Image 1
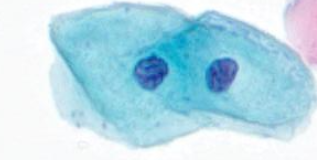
Gynecologic cytology (Pap test).
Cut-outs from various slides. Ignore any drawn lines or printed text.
The finding here is intermediate squamous cell(s).
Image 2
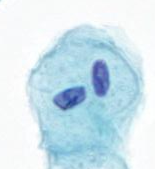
This shows intermediate squamous cell(s).
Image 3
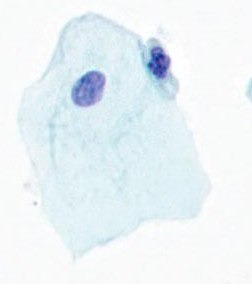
Intermediate squamous cell(s). Category: normal cellular component.
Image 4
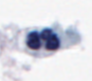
The finding here is neutrophil(s).
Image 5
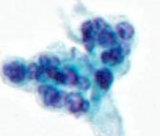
Neutrophil(s).